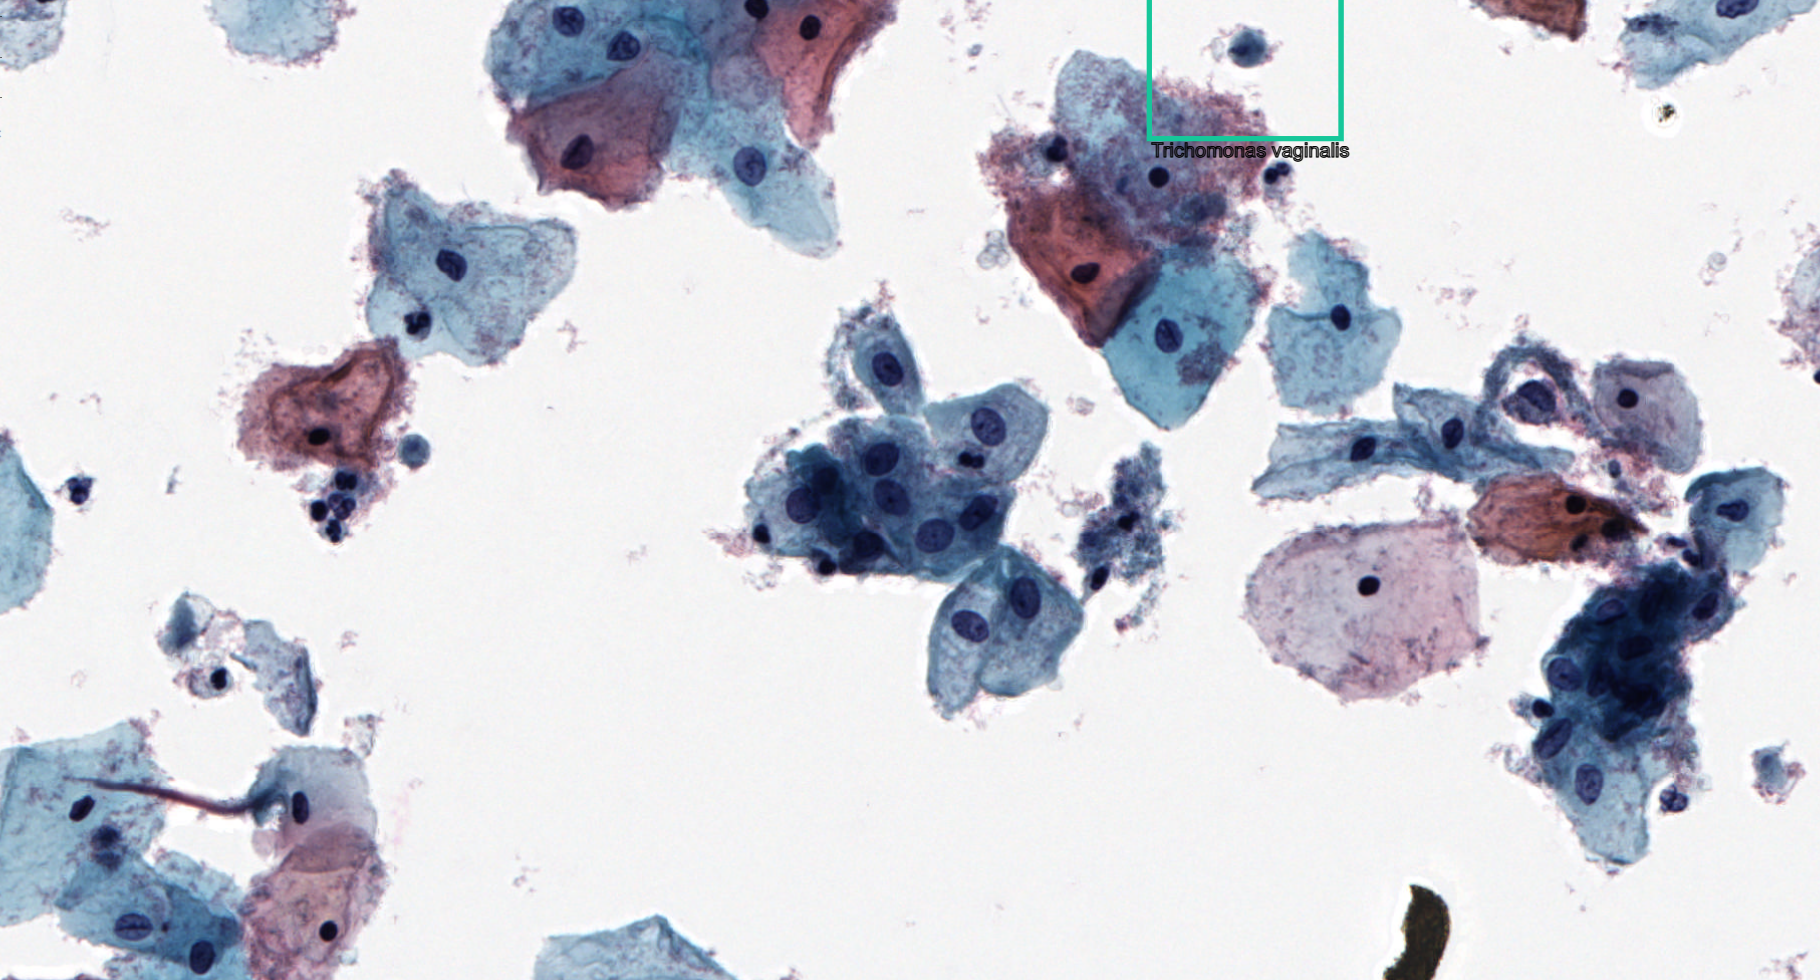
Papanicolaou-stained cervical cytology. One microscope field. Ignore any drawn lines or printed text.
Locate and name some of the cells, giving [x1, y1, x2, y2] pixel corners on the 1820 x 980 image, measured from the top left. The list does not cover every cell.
1. Trichomonas vaginalis: [316, 357, 514, 534]
2. Trichomonas vaginalis: [1675, 688, 1820, 858]